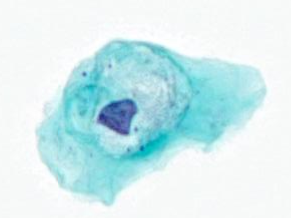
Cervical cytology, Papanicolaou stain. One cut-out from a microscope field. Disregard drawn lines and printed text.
Finding: ASC-US
Category: epithelial cell abnormality, squamous